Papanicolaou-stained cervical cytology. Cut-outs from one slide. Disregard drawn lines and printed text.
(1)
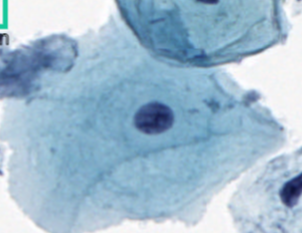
Read as intermediate squamous cell(s).
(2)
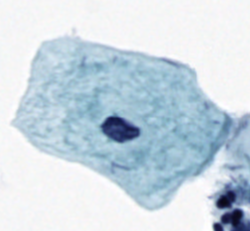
Intermediate squamous cell(s). Category: normal cellular component.
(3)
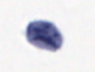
Lymphocyte(s).
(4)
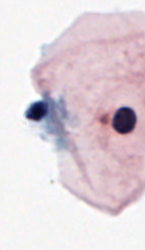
This shows superficial squamous cell(s).
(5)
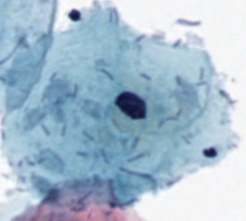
Interpretation: superficial squamous cell(s).